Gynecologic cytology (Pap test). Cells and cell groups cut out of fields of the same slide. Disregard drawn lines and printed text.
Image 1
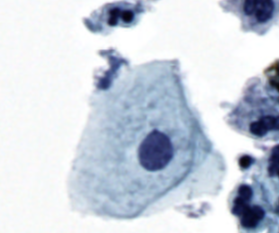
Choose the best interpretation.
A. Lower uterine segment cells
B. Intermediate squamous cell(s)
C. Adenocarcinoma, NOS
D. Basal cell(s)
B. Intermediate squamous cell(s)
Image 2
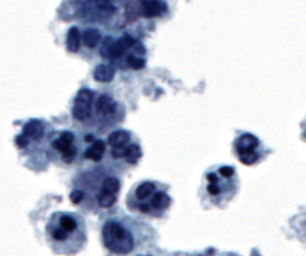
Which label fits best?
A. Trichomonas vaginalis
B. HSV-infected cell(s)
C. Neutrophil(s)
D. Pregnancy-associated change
C. Neutrophil(s)